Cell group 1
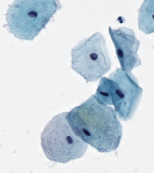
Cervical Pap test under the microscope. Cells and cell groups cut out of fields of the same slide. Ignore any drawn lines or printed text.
This shows intermediate squamous cell(s).
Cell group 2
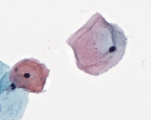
The finding here is superficial squamous cell(s).
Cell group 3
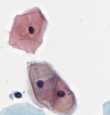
Interpretation: superficial squamous cell(s).
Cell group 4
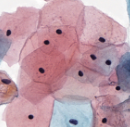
Seen here: superficial squamous cell(s) (category: normal cellular component).
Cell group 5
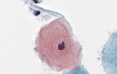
The finding here is superficial squamous cell(s).
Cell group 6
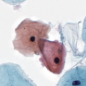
Superficial squamous cell(s). Category: normal cellular component.
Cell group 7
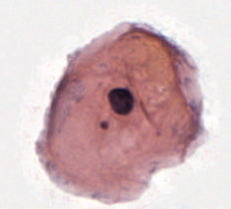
Superficial squamous cell(s).
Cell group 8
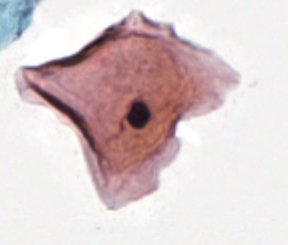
The finding here is superficial squamous cell(s).